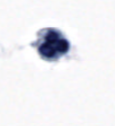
Pap test, light microscopy.
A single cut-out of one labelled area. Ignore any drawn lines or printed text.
Finding: neutrophil(s)